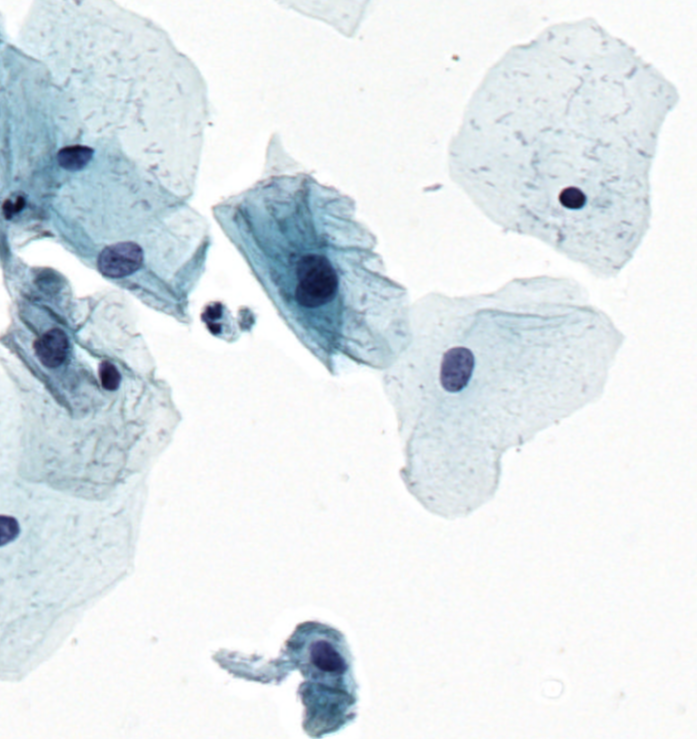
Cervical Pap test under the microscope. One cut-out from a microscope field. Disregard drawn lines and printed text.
The finding here is intermediate squamous cell(s).